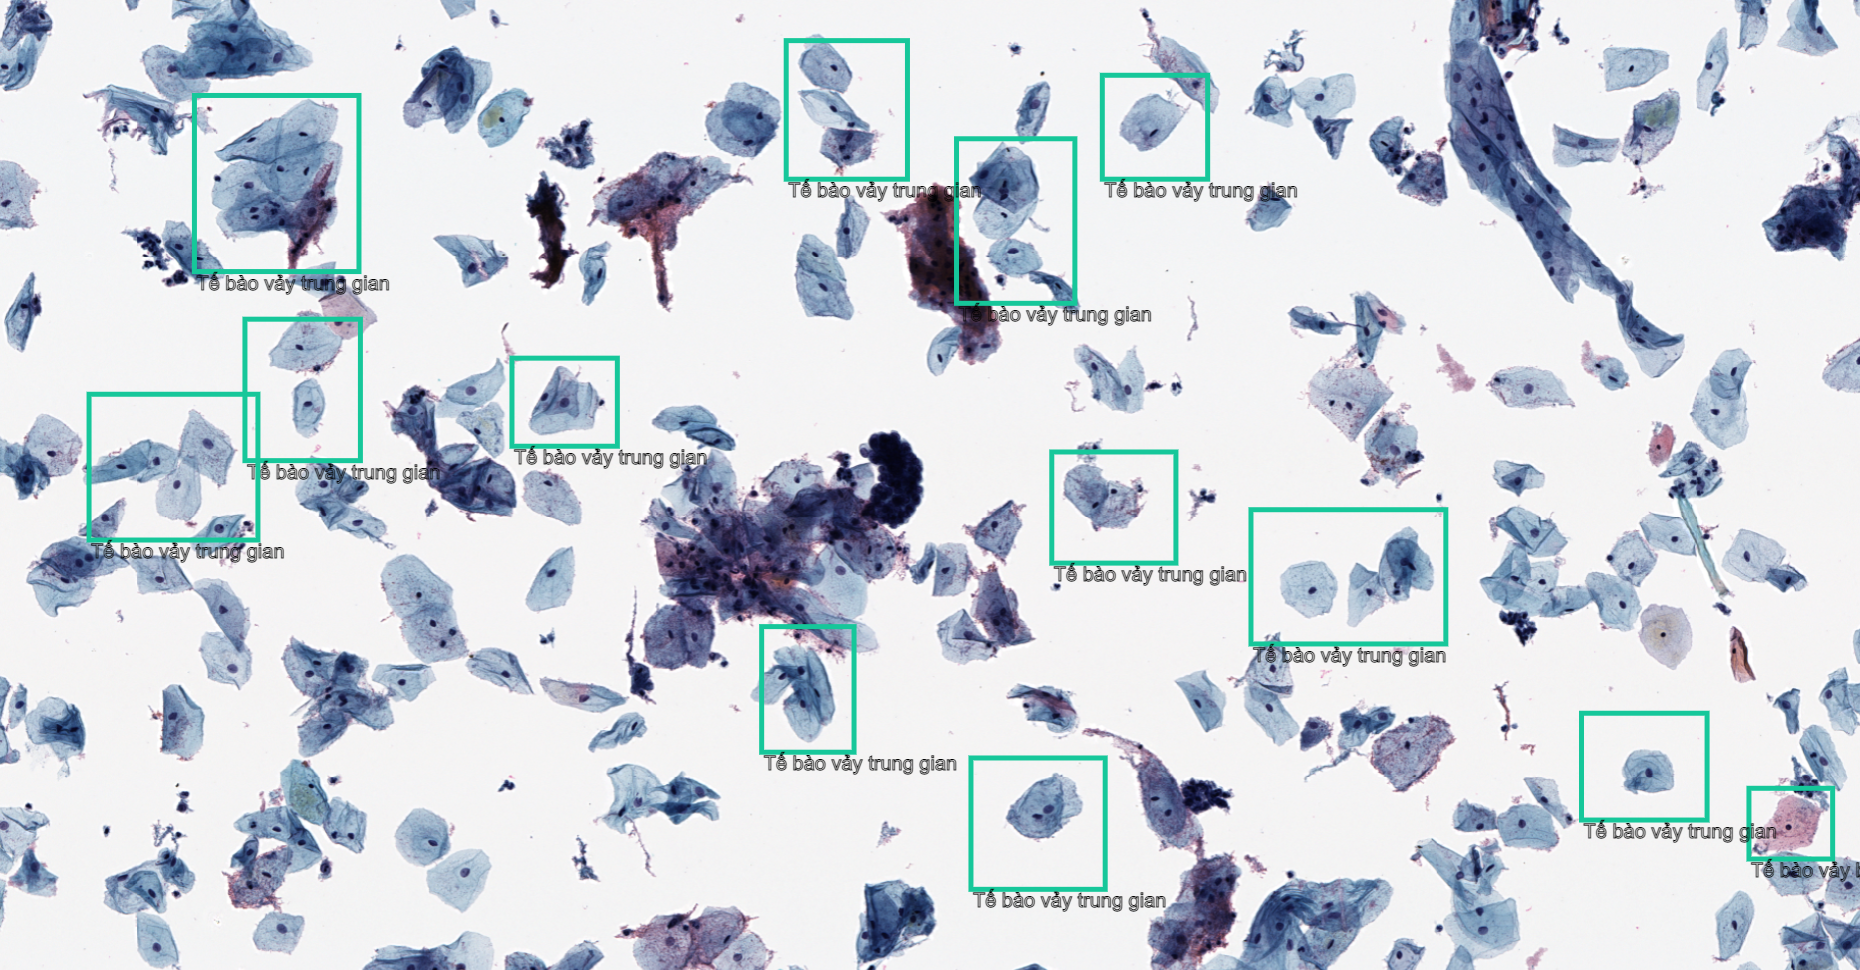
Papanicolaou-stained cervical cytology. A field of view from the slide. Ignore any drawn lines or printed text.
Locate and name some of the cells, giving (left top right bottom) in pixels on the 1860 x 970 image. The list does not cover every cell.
- (89 394 258 540): intermediate squamous cell(s)
- (194 95 359 272): intermediate squamous cell(s)
- (245 319 360 461): intermediate squamous cell(s)
- (366 553 485 689): intermediate squamous cell(s)
- (503 530 597 628): intermediate squamous cell(s)
- (512 358 617 446): intermediate squamous cell(s)
- (762 627 854 752): intermediate squamous cell(s)
- (767 215 880 365): intermediate squamous cell(s)
- (786 41 907 179): intermediate squamous cell(s)
- (957 139 1075 303): intermediate squamous cell(s)
- (971 758 1105 889): intermediate squamous cell(s)
- (1052 452 1176 563): intermediate squamous cell(s)
- (1102 75 1208 179): intermediate squamous cell(s)
- (1251 510 1446 644): intermediate squamous cell(s)
- (1582 713 1707 820): intermediate squamous cell(s)
- (1749 788 1833 859): superficial squamous cell(s)